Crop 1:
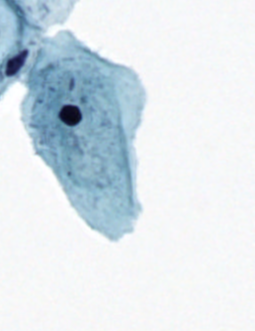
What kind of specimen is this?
Gynecologic cytology (Pap test).
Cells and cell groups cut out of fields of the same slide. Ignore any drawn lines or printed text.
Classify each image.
The finding here is superficial squamous cell(s).
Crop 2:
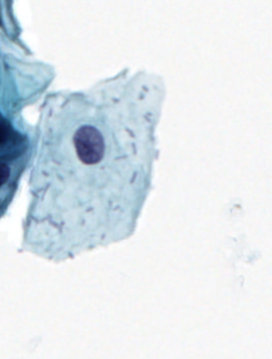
The finding here is intermediate squamous cell(s).
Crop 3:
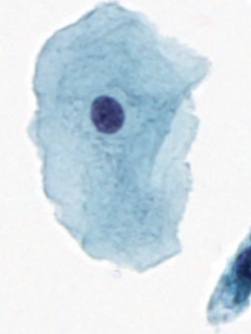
Interpretation: intermediate squamous cell(s).
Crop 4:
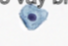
Parabasal cell(s).
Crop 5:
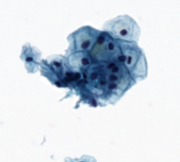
The finding here is intermediate squamous cell(s).
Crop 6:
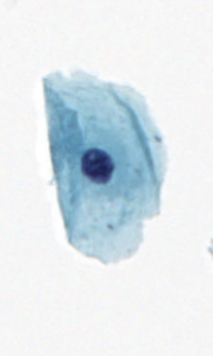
Seen here: intermediate squamous cell(s) (category: normal cellular component).